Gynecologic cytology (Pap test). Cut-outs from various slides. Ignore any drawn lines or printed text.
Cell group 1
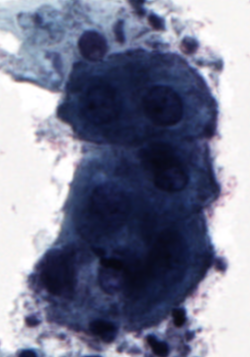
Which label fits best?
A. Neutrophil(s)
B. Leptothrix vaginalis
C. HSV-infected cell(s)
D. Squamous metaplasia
D. Squamous metaplasia
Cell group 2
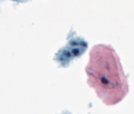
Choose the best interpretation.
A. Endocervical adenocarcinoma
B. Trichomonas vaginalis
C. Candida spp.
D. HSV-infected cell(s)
B. Trichomonas vaginalis
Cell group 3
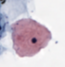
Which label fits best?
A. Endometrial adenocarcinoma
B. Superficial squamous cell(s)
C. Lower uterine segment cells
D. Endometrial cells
B. Superficial squamous cell(s)